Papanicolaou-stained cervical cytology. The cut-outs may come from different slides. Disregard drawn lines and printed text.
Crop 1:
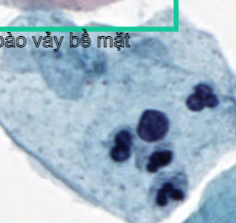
Finding: intermediate squamous cell(s)
Category: normal cellular component
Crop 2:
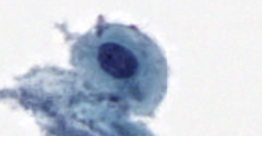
Finding: ASC-H
Category: epithelial cell abnormality, squamous
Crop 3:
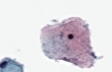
Finding: superficial squamous cell(s)
Category: normal cellular component
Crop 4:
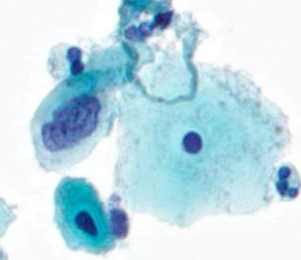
Finding: HSIL
Category: epithelial cell abnormality, squamous
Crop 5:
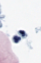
Finding: polymorphonuclear neutrophil(s)
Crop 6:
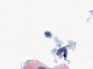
Finding: Trichomonas vaginalis
Category: organism